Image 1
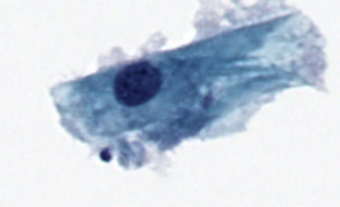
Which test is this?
Cervical cytology, Papanicolaou stain.
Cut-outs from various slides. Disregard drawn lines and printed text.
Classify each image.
Intermediate squamous cell(s). Category: normal cellular component.
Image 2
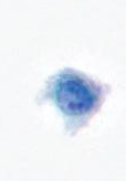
This shows neutrophil(s).
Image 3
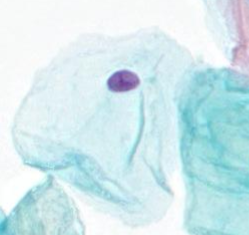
Intermediate squamous cell(s).
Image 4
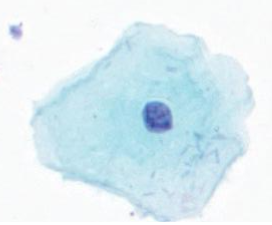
Seen here: intermediate squamous cell(s) (category: normal cellular component).
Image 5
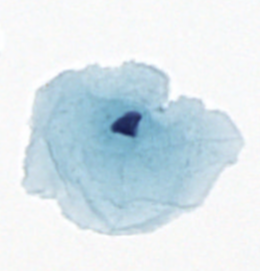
Interpretation: intermediate squamous cell(s).